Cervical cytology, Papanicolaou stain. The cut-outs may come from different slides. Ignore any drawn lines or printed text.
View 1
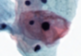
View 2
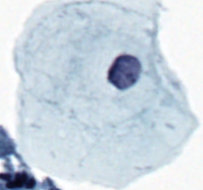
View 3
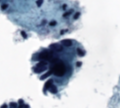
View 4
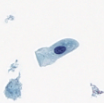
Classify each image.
View 1: atypical squamous cells of undetermined significance (ASC-US)
View 2: intermediate squamous cell(s)
View 3: adenocarcinoma in situ (AIS)
View 4: parabasal cell(s)